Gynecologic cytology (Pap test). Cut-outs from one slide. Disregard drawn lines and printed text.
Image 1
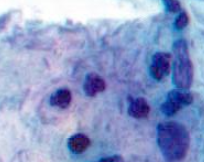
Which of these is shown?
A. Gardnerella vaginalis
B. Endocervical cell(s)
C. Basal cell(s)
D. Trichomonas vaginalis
A. Gardnerella vaginalis
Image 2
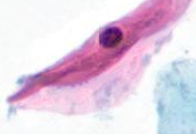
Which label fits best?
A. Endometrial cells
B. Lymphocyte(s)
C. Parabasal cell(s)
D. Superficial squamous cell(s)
D. Superficial squamous cell(s)